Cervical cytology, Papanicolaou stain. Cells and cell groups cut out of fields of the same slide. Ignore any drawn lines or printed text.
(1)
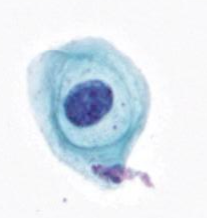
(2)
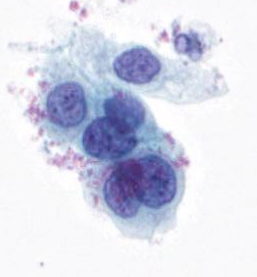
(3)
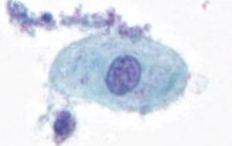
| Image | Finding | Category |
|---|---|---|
| 1 | low-grade squamous intraepithelial lesion (LSIL) | epithelial cell abnormality, squamous |
| 2 | atypical squamous cells, cannot exclude HSIL (ASC-H) | epithelial cell abnormality, squamous |
| 3 | squamous metaplasia | non-neoplastic finding |